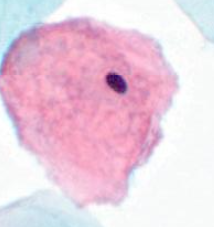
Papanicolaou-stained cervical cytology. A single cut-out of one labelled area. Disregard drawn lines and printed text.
Superficial squamous cell(s).